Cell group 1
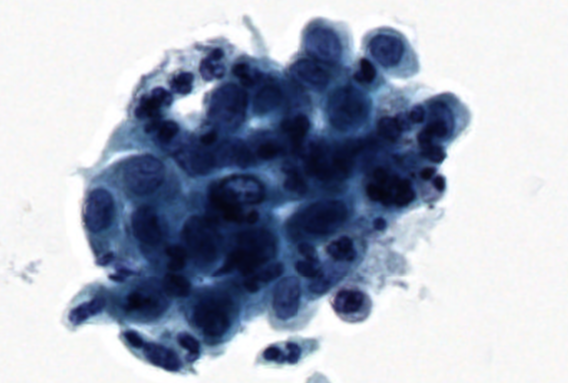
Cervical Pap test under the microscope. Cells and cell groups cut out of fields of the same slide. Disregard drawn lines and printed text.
{"finding": "HSIL", "category": "epithelial cell abnormality, squamous"}
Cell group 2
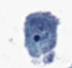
{"finding": "Gardnerella vaginalis", "category": "organism"}
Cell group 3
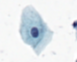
{"finding": "intermediate squamous cell(s)", "category": "normal cellular component"}
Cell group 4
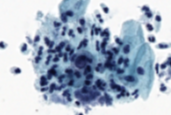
{"finding": "neutrophil(s)"}